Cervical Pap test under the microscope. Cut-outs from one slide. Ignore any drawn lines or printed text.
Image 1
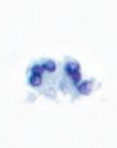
Interpretation: neutrophil(s).
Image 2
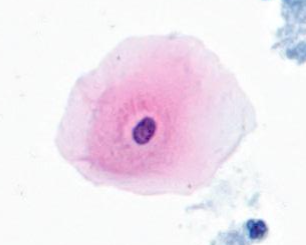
The finding here is squamous cell(s) with a perinuclear halo.
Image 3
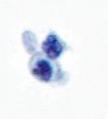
Interpretation: neutrophil(s).
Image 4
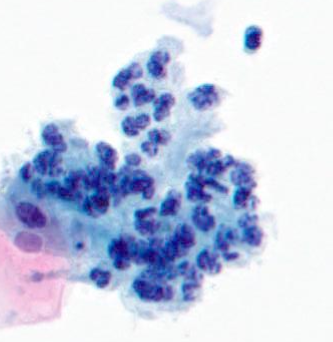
Neutrophil(s).
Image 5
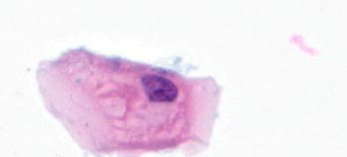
Keratotic change.